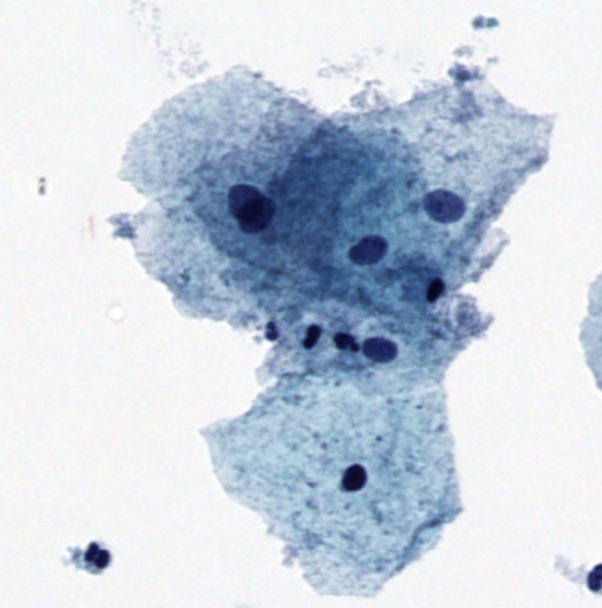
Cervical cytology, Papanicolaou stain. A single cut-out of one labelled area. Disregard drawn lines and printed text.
Interpretation: Gardnerella vaginalis.